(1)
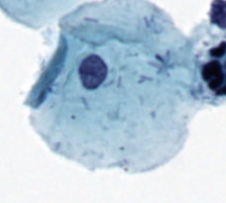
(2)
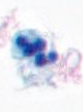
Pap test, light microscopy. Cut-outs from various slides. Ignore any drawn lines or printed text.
{"image_1": "intermediate squamous cell(s)", "image_2": "neutrophil(s)"}